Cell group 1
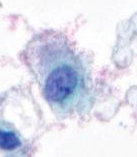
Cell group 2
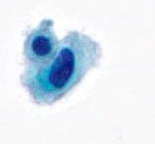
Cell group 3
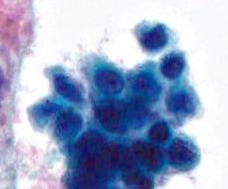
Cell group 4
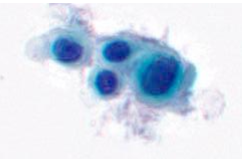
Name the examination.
Cervical Pap test under the microscope.
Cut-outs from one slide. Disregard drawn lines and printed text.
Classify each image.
Cell group 1: LSIL
Cell group 2: LSIL
Cell group 3: high-grade squamous intraepithelial lesion (HSIL)
Cell group 4: high-grade squamous intraepithelial lesion (HSIL)